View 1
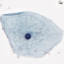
Papanicolaou-stained cervical cytology.
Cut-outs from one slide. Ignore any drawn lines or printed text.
Interpretation: intermediate squamous cell(s).
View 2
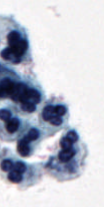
The finding here is neutrophil(s).
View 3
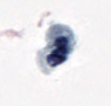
Read as neutrophil(s).
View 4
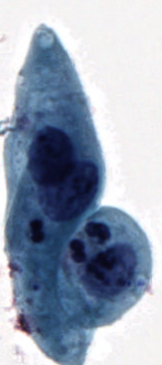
This shows atypical squamous cells of undetermined significance (ASC-US).
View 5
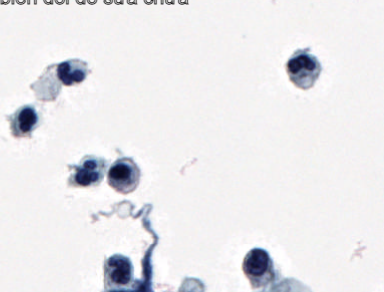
This shows neutrophil(s).
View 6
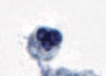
Interpretation: neutrophil(s).
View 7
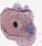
The finding here is superficial squamous cell(s).
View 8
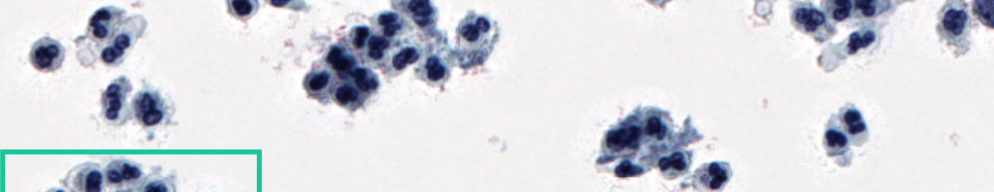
Interpretation: neutrophil(s).